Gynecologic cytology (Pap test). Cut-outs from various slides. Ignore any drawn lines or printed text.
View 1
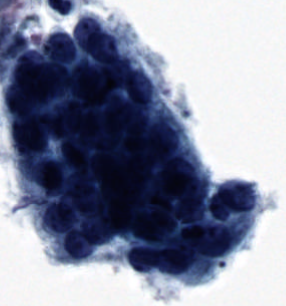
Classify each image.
Interpretation: endocervical glandular cell(s).
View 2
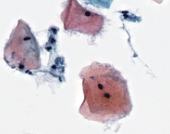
Seen here: superficial squamous cell(s) (category: normal cellular component).
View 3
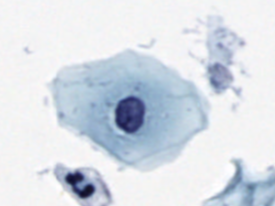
Read as intermediate squamous cell(s).
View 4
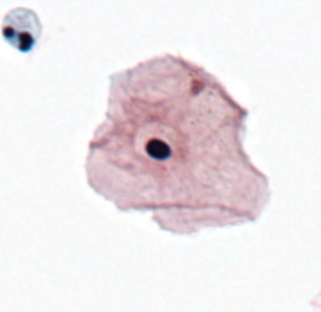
Read as superficial squamous cell(s).
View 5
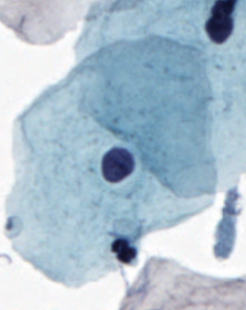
Intermediate squamous cell(s). Category: normal cellular component.